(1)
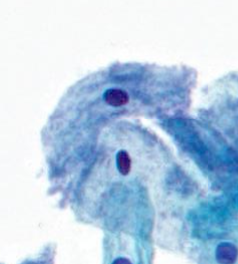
Gynecologic cytology (Pap test).
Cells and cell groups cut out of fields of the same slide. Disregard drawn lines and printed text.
Finding: shift in flora suggestive of bacterial vaginosis
Category: organism
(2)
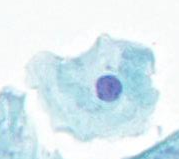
Finding: intermediate squamous cell(s)
Category: normal cellular component
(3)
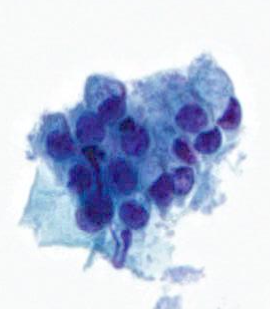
Finding: endocervical cell(s)
Category: normal cellular component
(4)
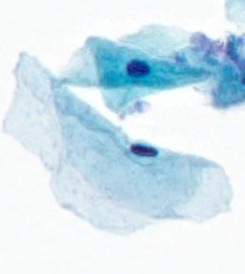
Finding: superficial squamous cell(s)
Category: normal cellular component
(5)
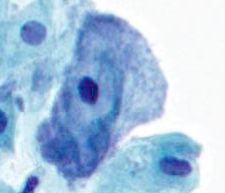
Finding: shift in flora suggestive of bacterial vaginosis
Category: organism